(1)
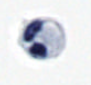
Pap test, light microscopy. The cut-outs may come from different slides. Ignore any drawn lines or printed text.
Finding: polymorphonuclear neutrophil(s)
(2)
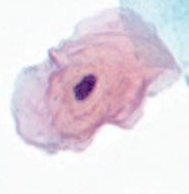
Finding: superficial squamous cell(s)
Category: normal cellular component
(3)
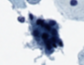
Finding: parabasal cell(s)
Category: normal cellular component
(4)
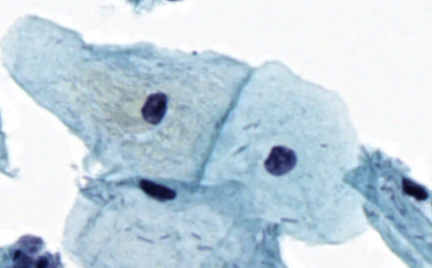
Finding: intermediate squamous cell(s)
Category: normal cellular component
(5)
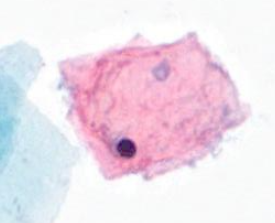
Finding: superficial squamous cell(s)
Category: normal cellular component
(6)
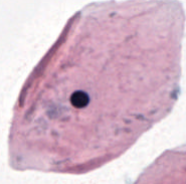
Finding: superficial squamous cell(s)
Category: normal cellular component